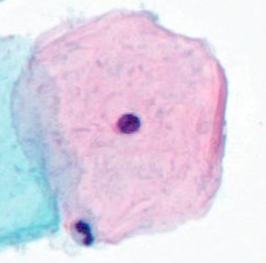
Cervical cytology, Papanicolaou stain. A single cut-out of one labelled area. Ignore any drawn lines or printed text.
The finding here is superficial squamous cell(s).